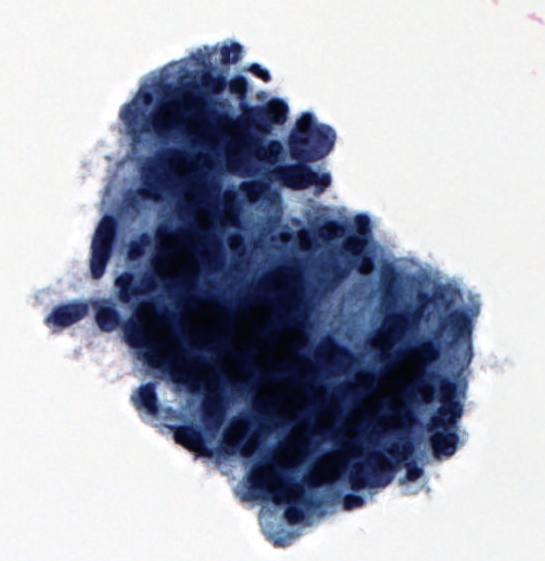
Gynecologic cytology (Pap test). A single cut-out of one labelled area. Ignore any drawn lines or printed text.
Finding: high-grade squamous intraepithelial lesion (HSIL)
Category: epithelial cell abnormality, squamous